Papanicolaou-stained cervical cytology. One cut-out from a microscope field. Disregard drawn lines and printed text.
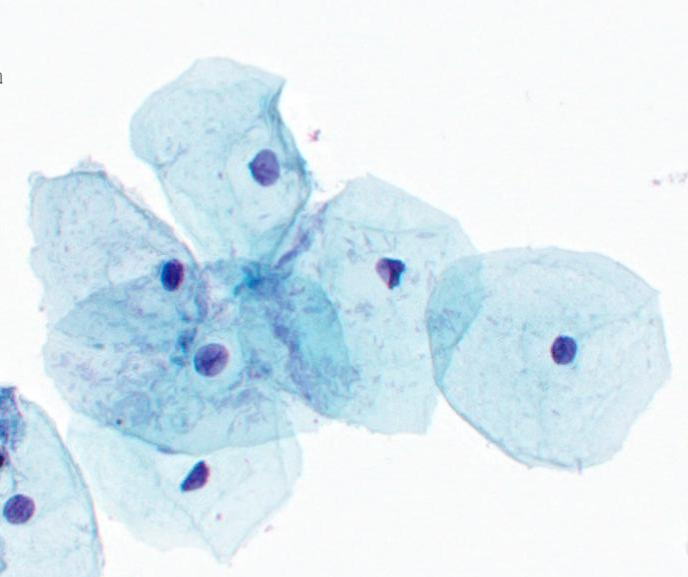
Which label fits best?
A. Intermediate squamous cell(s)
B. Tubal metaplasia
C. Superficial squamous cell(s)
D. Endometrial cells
A. Intermediate squamous cell(s)